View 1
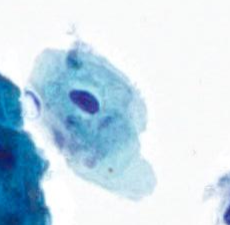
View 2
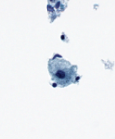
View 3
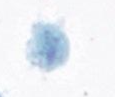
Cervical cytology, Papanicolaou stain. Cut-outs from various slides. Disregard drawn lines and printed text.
View 1: Trichomonas vaginalis
View 2: Gardnerella vaginalis (shift in flora suggestive of bacterial vaginosis)
View 3: Trichomonas vaginalis